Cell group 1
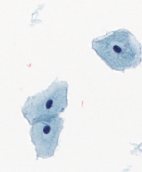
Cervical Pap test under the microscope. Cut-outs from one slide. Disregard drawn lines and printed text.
{"finding": "intermediate squamous cell(s)", "category": "normal cellular component"}
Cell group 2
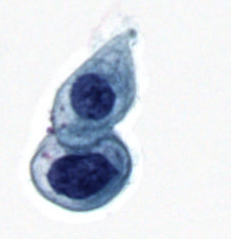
{"finding": "LSIL", "category": "epithelial cell abnormality, squamous"}
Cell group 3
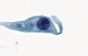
{"finding": "squamous metaplasia", "category": "non-neoplastic finding"}
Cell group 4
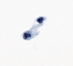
{"finding": "neutrophil(s)"}
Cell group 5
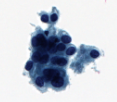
{"finding": "squamous metaplasia", "category": "non-neoplastic finding"}